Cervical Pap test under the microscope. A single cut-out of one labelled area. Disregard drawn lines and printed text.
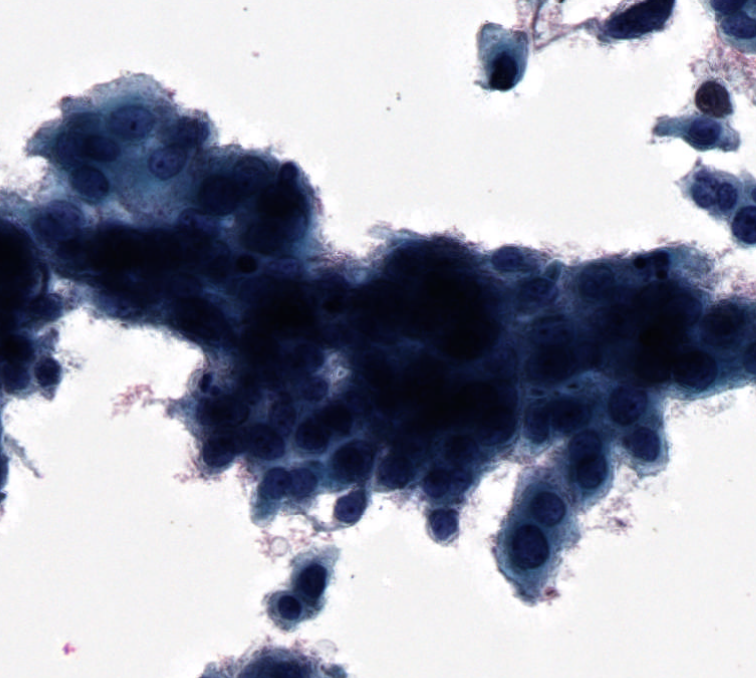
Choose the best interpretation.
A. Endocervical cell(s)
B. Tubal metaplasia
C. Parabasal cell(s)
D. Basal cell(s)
C. Parabasal cell(s)